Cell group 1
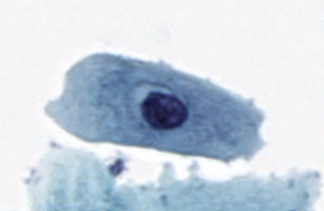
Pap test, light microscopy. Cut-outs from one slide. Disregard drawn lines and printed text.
ASC-US. Category: epithelial cell abnormality, squamous.
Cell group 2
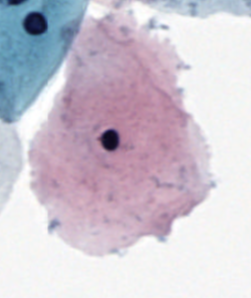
The finding here is superficial squamous cell(s).
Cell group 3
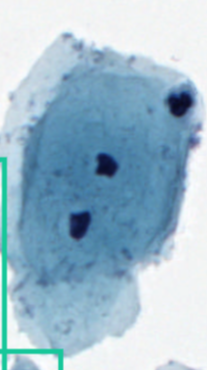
Superficial squamous cell(s).
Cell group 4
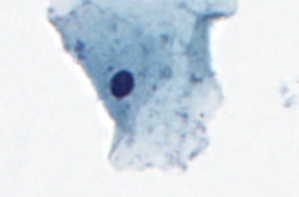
Superficial squamous cell(s).
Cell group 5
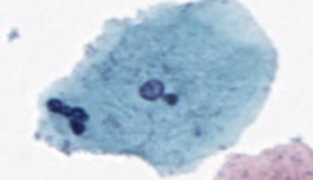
Intermediate squamous cell(s). Category: normal cellular component.
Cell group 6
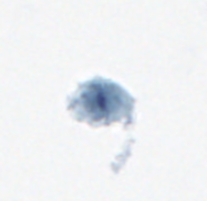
Read as Trichomonas vaginalis.
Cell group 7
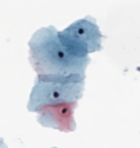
Superficial squamous cell(s).
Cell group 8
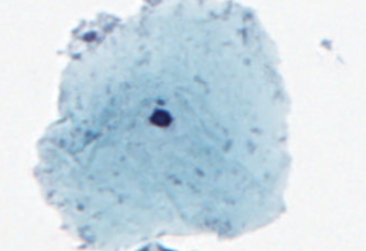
Read as superficial squamous cell(s).